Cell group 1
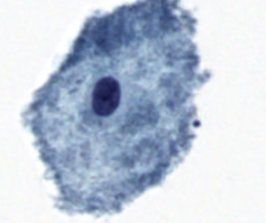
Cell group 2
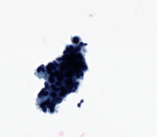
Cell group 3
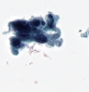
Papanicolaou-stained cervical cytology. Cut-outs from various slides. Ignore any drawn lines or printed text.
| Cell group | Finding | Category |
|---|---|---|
| 1 | shift in flora suggestive of bacterial vaginosis | organism |
| 2 | ASC-H | epithelial cell abnormality, squamous |
| 3 | HSIL | epithelial cell abnormality, squamous |